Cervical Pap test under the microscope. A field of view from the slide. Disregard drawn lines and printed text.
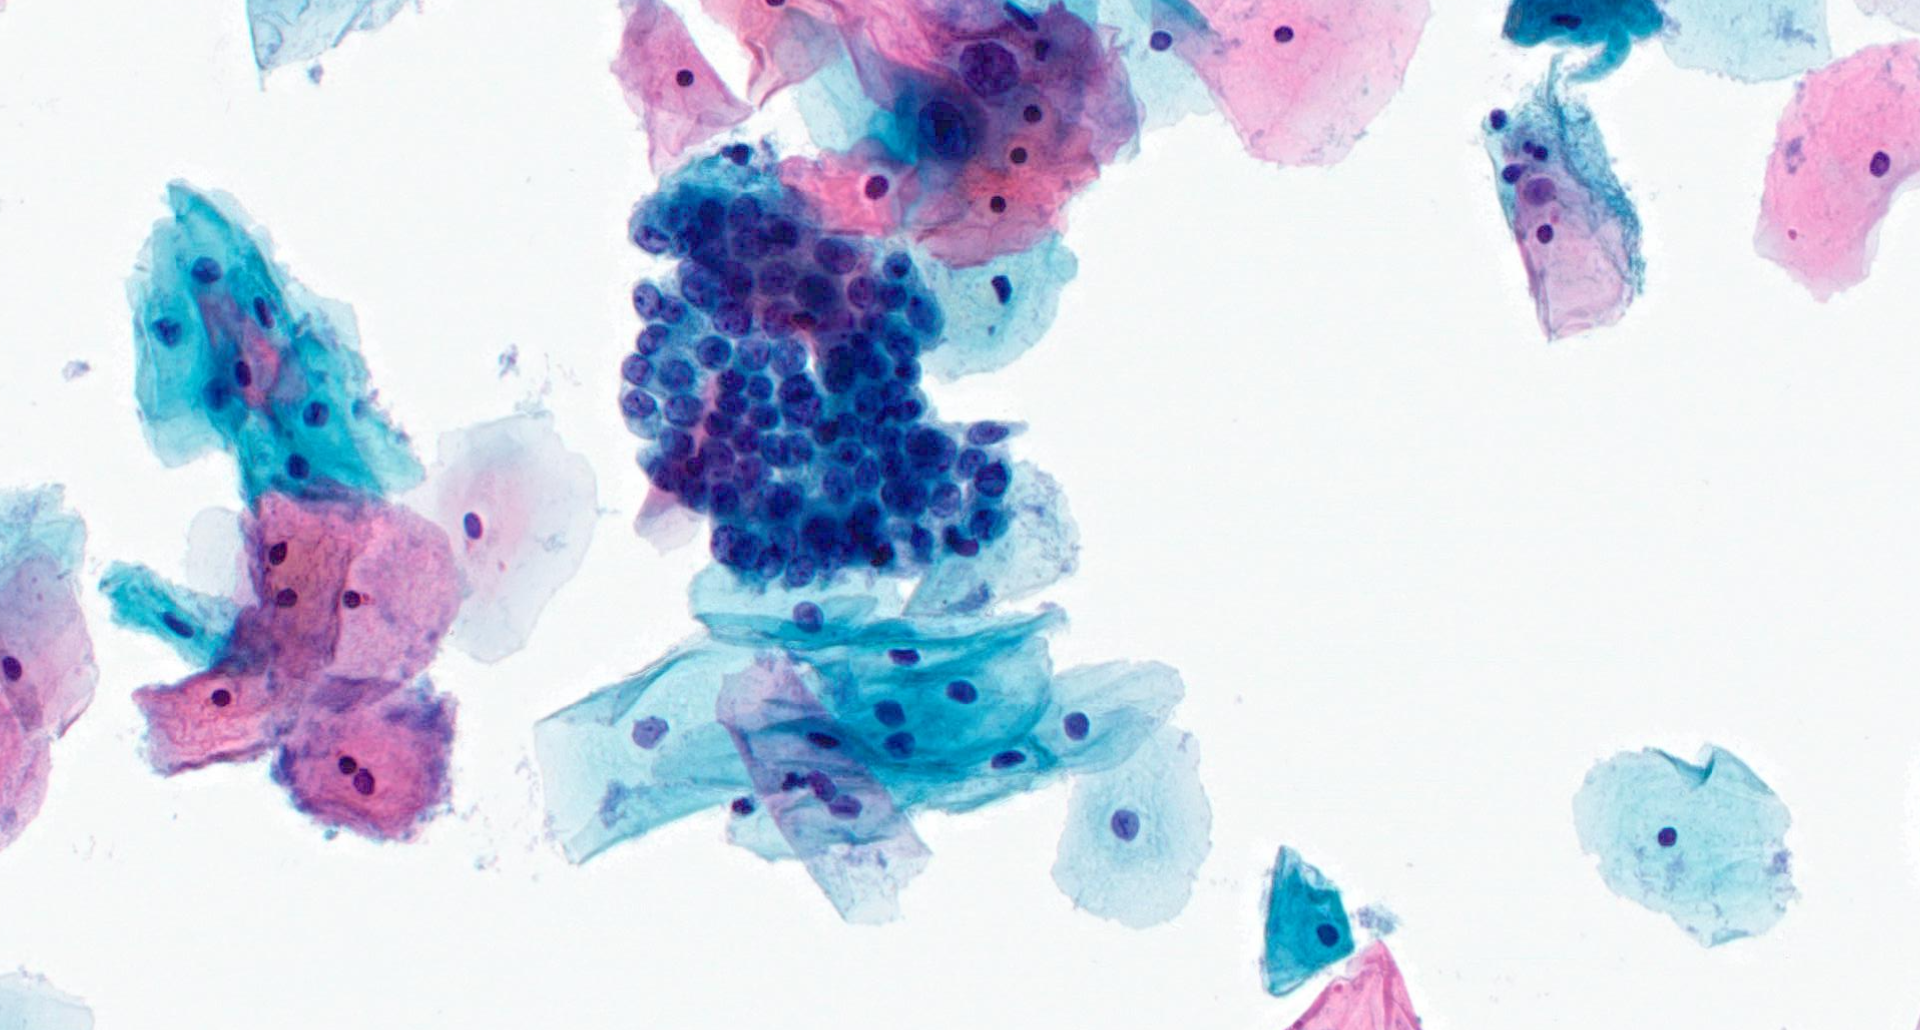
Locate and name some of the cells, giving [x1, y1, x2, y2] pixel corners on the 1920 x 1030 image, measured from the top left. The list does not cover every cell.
1. Intermediate squamous cell(s): [38, 119, 447, 512]
2. Superficial squamous cell(s): [392, 397, 616, 672]
3. Intermediate squamous cell(s): [535, 548, 1259, 976]
4. Endocervical glandular cell(s): [600, 157, 1026, 582]
5. ASC-US: [760, 2, 1108, 207]
6. Superficial squamous cell(s): [1457, 67, 1647, 358]
7. Superficial squamous cell(s): [1552, 694, 1818, 952]